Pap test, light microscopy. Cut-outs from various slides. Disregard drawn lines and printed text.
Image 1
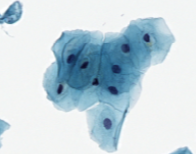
{"finding": "intermediate squamous cell(s)", "category": "normal cellular component"}
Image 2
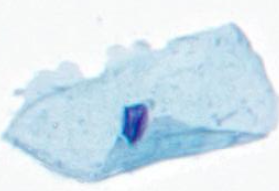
{"finding": "superficial squamous cell(s)", "category": "normal cellular component"}
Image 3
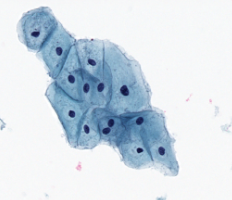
{"finding": "intermediate squamous cell(s)", "category": "normal cellular component"}